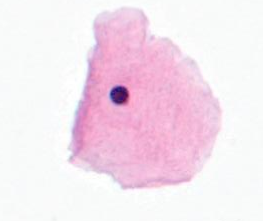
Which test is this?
Gynecologic cytology (Pap test).
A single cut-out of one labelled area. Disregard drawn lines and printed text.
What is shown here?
Interpretation: superficial squamous cell(s).